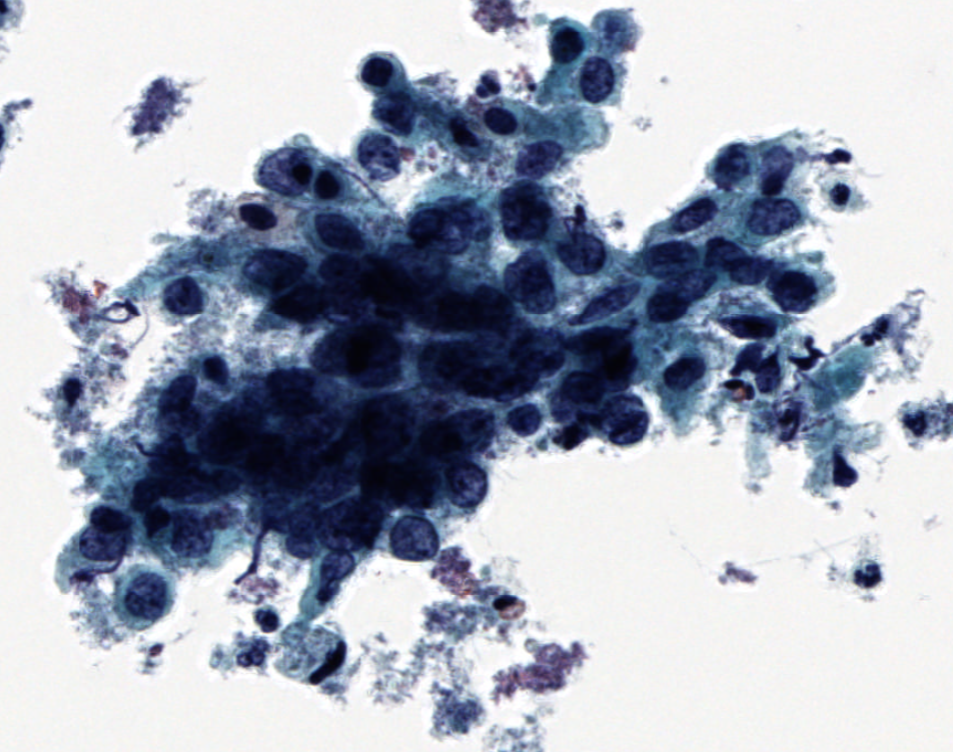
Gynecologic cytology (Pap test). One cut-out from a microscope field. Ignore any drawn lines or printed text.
Finding: squamous cell carcinoma
Category: epithelial cell abnormality, squamous